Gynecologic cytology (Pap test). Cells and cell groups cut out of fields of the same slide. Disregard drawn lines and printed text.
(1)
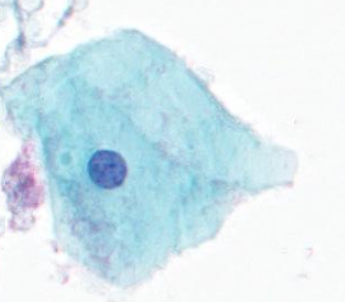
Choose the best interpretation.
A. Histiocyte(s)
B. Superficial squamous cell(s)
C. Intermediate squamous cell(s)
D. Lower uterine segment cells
C. Intermediate squamous cell(s)
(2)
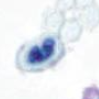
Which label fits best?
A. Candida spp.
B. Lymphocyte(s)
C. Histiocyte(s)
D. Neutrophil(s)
D. Neutrophil(s)
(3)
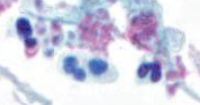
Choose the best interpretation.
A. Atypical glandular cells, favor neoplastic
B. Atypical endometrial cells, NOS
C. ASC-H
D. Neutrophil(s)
D. Neutrophil(s)